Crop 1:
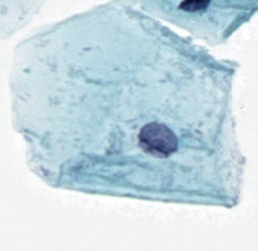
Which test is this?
Gynecologic cytology (Pap test).
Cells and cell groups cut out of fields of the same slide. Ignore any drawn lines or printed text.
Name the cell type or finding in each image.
Intermediate squamous cell(s). Category: normal cellular component.
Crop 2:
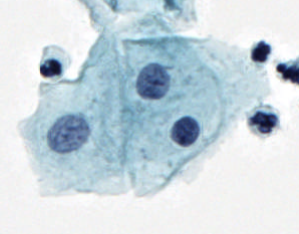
This shows intermediate squamous cell(s).
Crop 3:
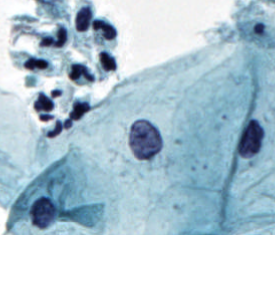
The finding here is intermediate squamous cell(s).
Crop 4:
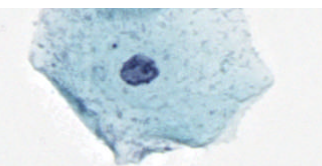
Intermediate squamous cell(s).
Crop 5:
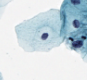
Seen here: intermediate squamous cell(s) (category: normal cellular component).
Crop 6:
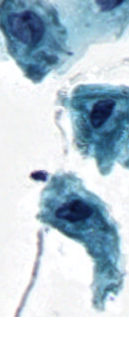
Read as Candida spp.
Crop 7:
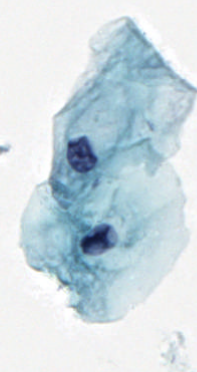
Interpretation: intermediate squamous cell(s).
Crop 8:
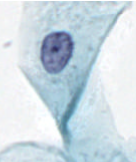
Intermediate squamous cell(s). Category: normal cellular component.